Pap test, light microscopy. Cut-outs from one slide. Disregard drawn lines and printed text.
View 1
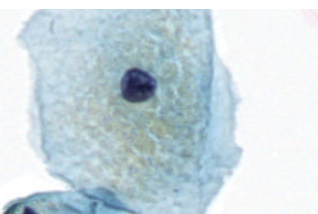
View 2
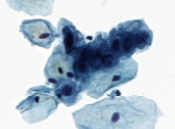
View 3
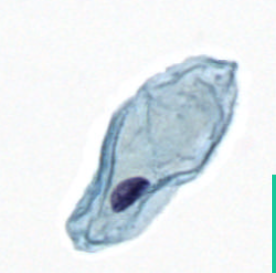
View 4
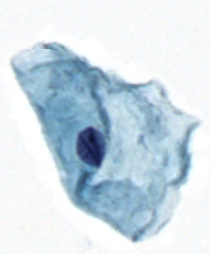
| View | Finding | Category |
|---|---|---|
| 1 | intermediate squamous cell(s) | normal cellular component |
| 2 | low-grade squamous intraepithelial lesion (LSIL) | epithelial cell abnormality, squamous |
| 3 | intermediate squamous cell(s) | normal cellular component |
| 4 | intermediate squamous cell(s) | normal cellular component |